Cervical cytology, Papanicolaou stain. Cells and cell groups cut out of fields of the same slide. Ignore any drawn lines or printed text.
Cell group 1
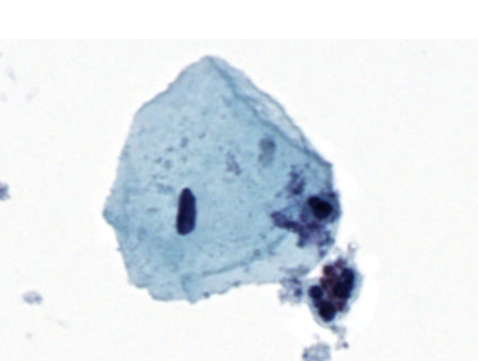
Finding: superficial squamous cell(s)
Category: normal cellular component
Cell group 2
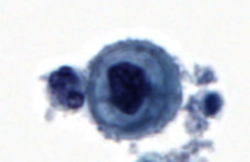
Finding: Gardnerella vaginalis
Category: organism
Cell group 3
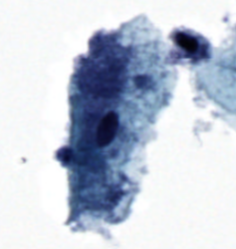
Finding: Gardnerella vaginalis
Category: organism